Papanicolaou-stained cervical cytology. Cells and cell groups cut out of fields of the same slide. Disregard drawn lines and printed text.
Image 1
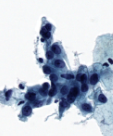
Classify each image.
High-grade squamous intraepithelial lesion (HSIL). Category: epithelial cell abnormality, squamous.
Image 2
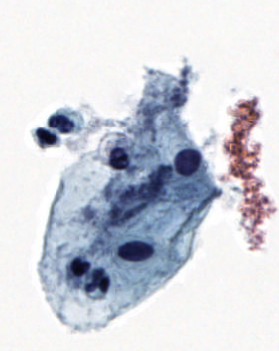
Seen here: superficial squamous cell(s) (category: normal cellular component).
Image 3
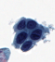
High-grade squamous intraepithelial lesion (HSIL).
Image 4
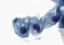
The finding here is LSIL.
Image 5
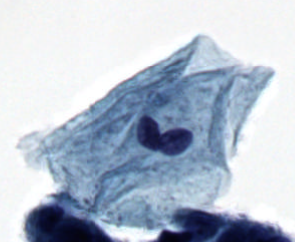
Seen here: superficial squamous cell(s) (category: normal cellular component).
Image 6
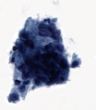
The finding here is high-grade squamous intraepithelial lesion (HSIL).